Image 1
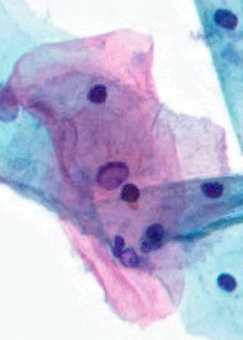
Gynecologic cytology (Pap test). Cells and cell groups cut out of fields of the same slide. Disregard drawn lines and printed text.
Seen here: superficial squamous cell(s) (category: normal cellular component).
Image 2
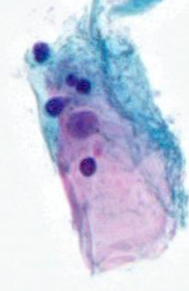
The finding here is superficial squamous cell(s).
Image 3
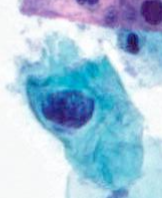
Atypical squamous cells of undetermined significance (ASC-US). Category: epithelial cell abnormality, squamous.
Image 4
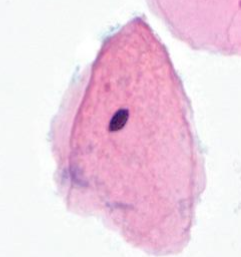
Interpretation: superficial squamous cell(s).
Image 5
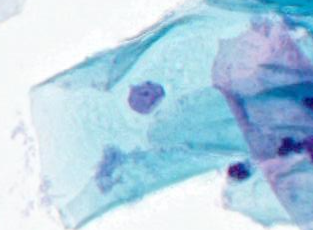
Intermediate squamous cell(s).